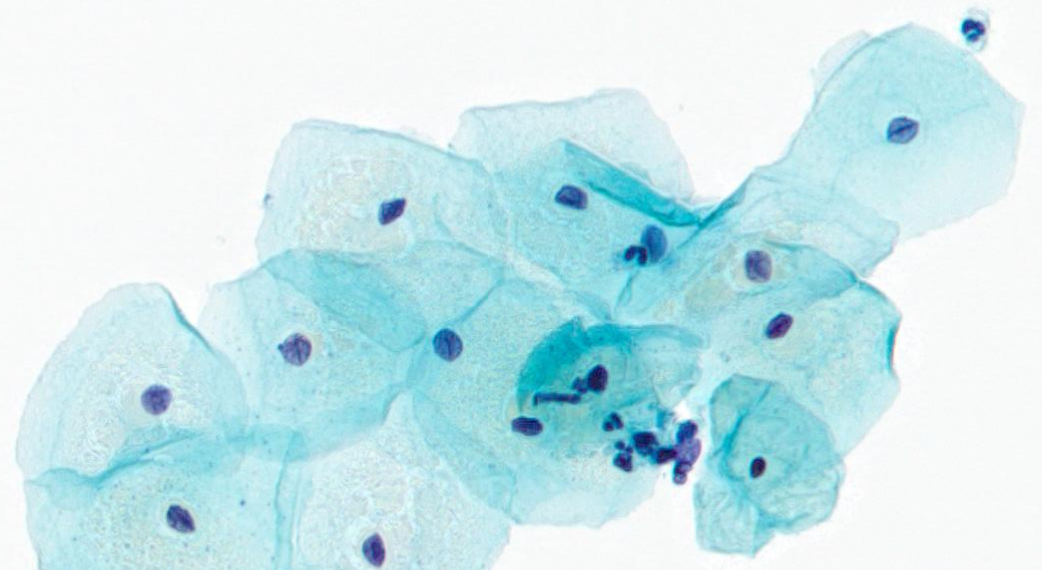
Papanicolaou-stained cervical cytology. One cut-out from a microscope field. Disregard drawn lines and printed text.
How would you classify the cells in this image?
Interpretation: intermediate squamous cell(s).